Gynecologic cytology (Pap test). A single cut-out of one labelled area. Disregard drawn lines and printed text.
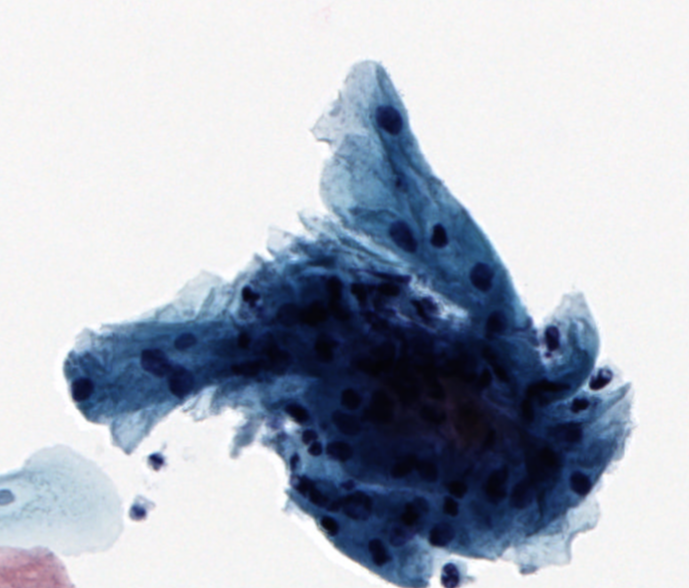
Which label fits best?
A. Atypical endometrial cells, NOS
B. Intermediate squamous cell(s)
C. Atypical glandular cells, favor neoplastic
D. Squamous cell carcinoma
B. Intermediate squamous cell(s)